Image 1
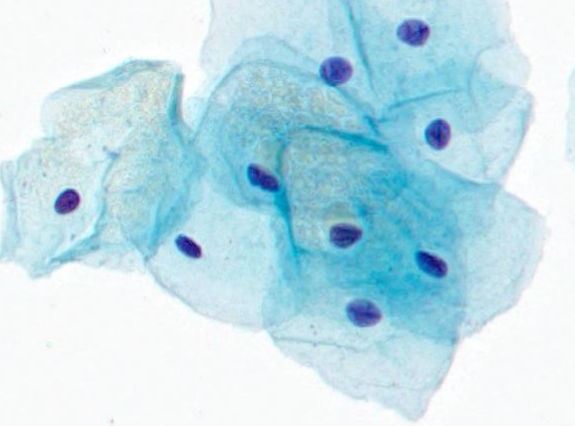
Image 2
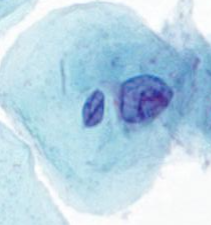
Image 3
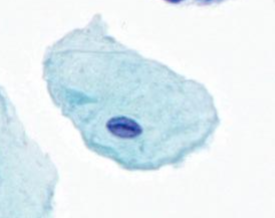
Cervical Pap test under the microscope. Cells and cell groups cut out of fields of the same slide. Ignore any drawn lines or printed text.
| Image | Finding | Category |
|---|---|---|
| 1 | intermediate squamous cell(s) | normal cellular component |
| 2 | ASC-US | epithelial cell abnormality, squamous |
| 3 | intermediate squamous cell(s) | normal cellular component |